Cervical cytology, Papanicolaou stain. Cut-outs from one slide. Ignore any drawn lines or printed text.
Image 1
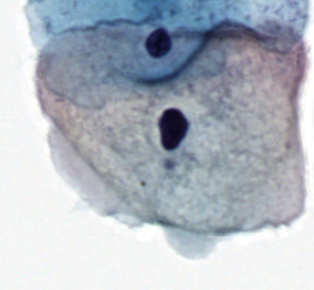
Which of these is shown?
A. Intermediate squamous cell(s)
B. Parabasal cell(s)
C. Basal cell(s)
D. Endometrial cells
A. Intermediate squamous cell(s)
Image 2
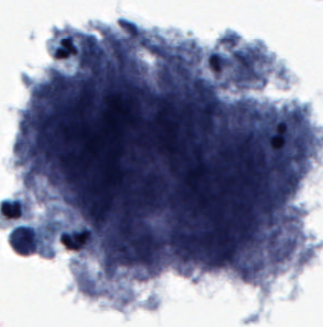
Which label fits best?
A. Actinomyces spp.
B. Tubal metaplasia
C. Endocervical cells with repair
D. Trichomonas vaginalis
A. Actinomyces spp.